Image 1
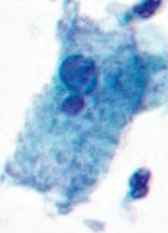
Gynecologic cytology (Pap test).
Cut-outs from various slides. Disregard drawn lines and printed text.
Atypical squamous cells of undetermined significance (ASC-US). Category: epithelial cell abnormality, squamous.
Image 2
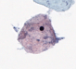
Read as Gardnerella vaginalis (shift in flora suggestive of bacterial vaginosis).